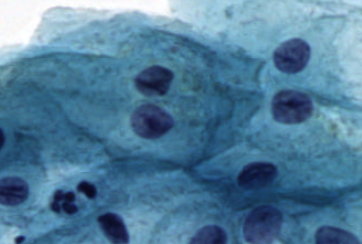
Cervical Pap test under the microscope.
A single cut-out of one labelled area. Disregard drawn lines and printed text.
Intermediate squamous cell(s). Category: normal cellular component.